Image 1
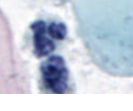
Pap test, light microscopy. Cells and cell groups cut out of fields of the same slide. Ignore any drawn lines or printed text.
This shows neutrophil(s).
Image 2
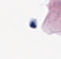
Read as neutrophil(s).
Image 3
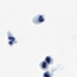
The finding here is neutrophil(s).